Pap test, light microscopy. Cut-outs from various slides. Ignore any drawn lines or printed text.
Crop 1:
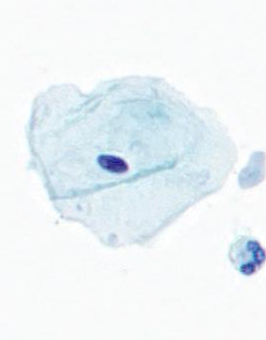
Interpretation: superficial squamous cell(s).
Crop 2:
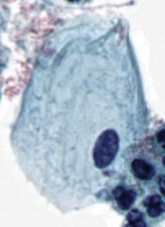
Seen here: intermediate squamous cell(s) (category: normal cellular component).
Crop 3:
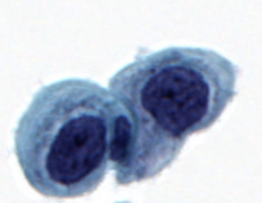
The finding here is high-grade squamous intraepithelial lesion (HSIL).
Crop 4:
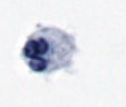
The finding here is polymorphonuclear neutrophil(s).